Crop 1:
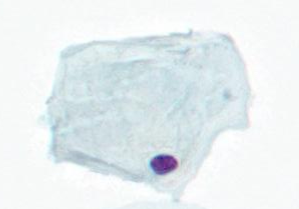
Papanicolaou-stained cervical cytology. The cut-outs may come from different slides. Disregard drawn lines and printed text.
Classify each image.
Interpretation: superficial squamous cell(s).
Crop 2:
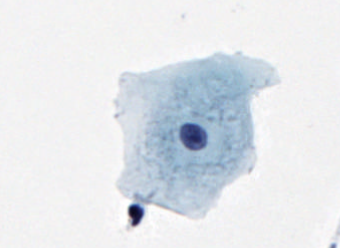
Read as intermediate squamous cell(s).
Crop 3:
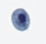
Parabasal cell(s).
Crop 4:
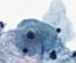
Intermediate squamous cell(s).
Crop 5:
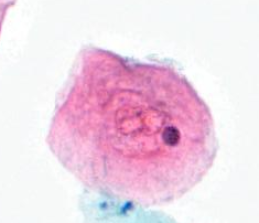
Superficial squamous cell(s).
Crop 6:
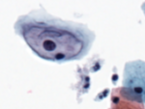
The finding here is LSIL.
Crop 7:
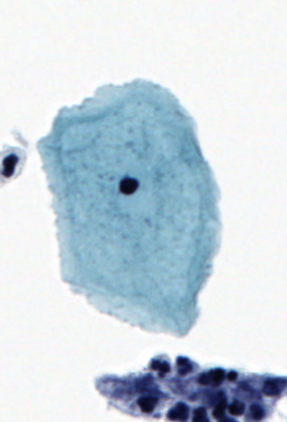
Superficial squamous cell(s). Category: normal cellular component.
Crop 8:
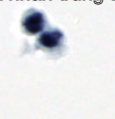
Read as polymorphonuclear neutrophil(s).